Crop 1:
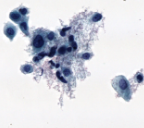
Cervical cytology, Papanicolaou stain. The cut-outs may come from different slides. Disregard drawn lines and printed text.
Interpretation: squamous cell carcinoma (SCC).
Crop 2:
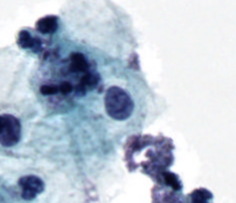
The finding here is intermediate squamous cell(s).
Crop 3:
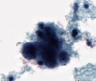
Read as adenocarcinoma, not otherwise specified.
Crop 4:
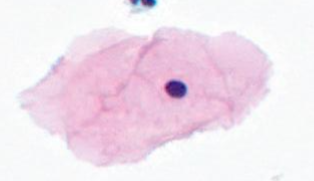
Seen here: superficial squamous cell(s) (category: normal cellular component).
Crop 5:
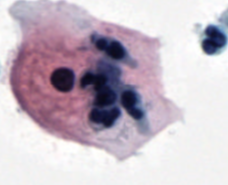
Seen here: superficial squamous cell(s) (category: normal cellular component).
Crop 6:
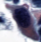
Seen here: squamous cell carcinoma (SCC) (category: epithelial cell abnormality, squamous).
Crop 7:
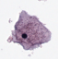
Interpretation: superficial squamous cell(s).
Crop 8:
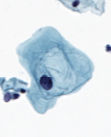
Read as low-grade squamous intraepithelial lesion (LSIL).